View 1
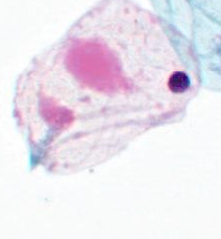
Gynecologic cytology (Pap test).
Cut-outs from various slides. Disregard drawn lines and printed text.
Superficial squamous cell(s).
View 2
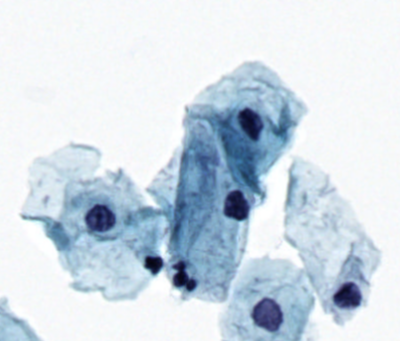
Interpretation: intermediate squamous cell(s).
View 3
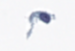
This shows endocervical glandular cell(s).
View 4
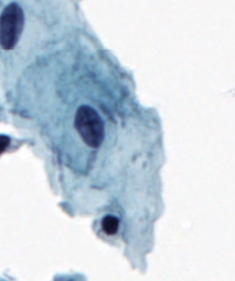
Seen here: intermediate squamous cell(s) (category: normal cellular component).
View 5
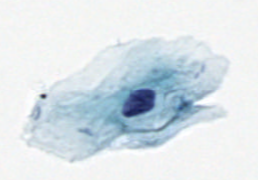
The finding here is intermediate squamous cell(s).
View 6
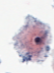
Seen here: shift in flora suggestive of bacterial vaginosis (category: organism).